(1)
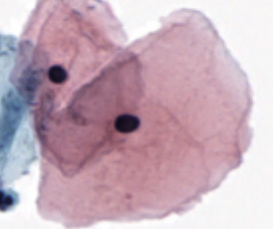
Gynecologic cytology (Pap test).
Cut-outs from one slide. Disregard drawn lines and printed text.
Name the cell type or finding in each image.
Read as superficial squamous cell(s).
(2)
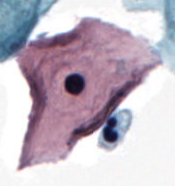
Interpretation: superficial squamous cell(s).